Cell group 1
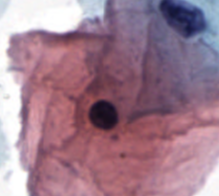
Cervical cytology, Papanicolaou stain.
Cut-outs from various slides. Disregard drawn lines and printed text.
{"finding": "superficial squamous cell(s)", "category": "normal cellular component"}
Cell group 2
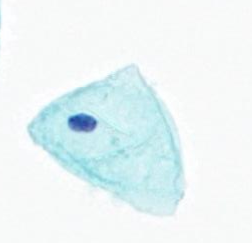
{"finding": "intermediate squamous cell(s)", "category": "normal cellular component"}
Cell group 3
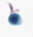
{"finding": "squamous metaplasia", "category": "non-neoplastic finding"}
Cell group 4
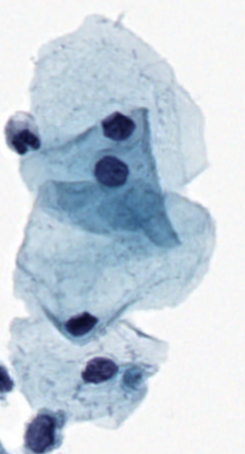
{"finding": "intermediate squamous cell(s)", "category": "normal cellular component"}
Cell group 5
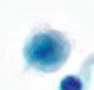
{"finding": "Trichomonas vaginalis", "category": "organism"}